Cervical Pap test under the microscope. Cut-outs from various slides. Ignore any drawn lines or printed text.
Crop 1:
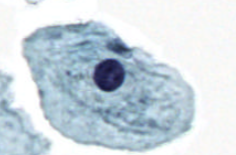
{"finding": "intermediate squamous cell(s)", "category": "normal cellular component"}
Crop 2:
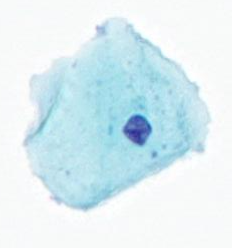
{"finding": "intermediate squamous cell(s)", "category": "normal cellular component"}
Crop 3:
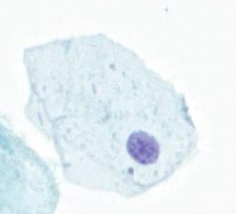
{"finding": "intermediate squamous cell(s)", "category": "normal cellular component"}
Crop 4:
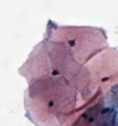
{"finding": "superficial squamous cell(s)", "category": "normal cellular component"}
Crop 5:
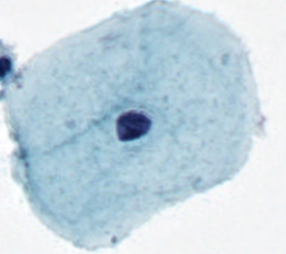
{"finding": "intermediate squamous cell(s)", "category": "normal cellular component"}
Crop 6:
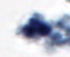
{"finding": "neutrophil(s)"}
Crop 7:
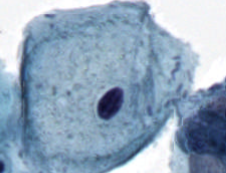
{"finding": "superficial squamous cell(s)", "category": "normal cellular component"}
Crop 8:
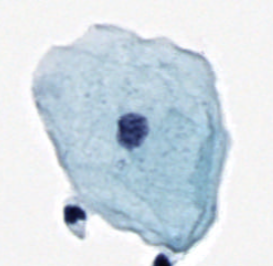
{"finding": "intermediate squamous cell(s)", "category": "normal cellular component"}